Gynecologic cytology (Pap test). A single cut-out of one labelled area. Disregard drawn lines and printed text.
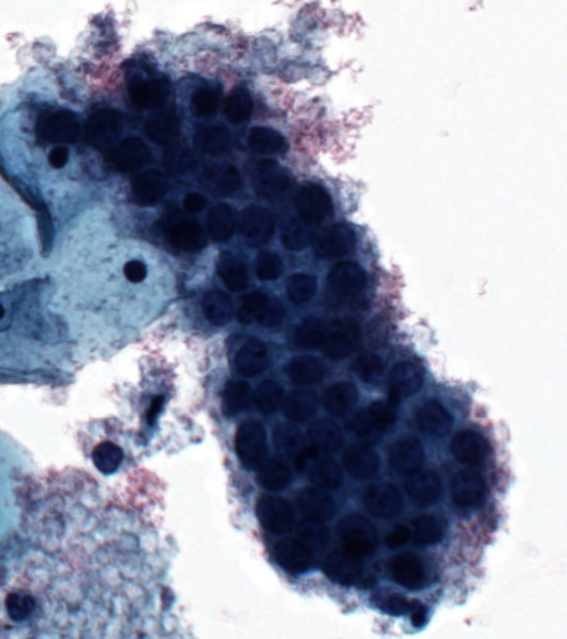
{"finding": "endometrial cells"}